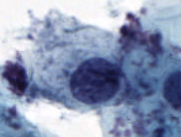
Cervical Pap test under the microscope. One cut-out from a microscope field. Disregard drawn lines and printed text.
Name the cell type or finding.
The finding here is atypical squamous cells of undetermined significance (ASC-US).